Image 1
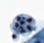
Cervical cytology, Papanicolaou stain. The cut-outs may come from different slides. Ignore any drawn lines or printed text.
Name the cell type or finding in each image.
This shows neutrophil(s).
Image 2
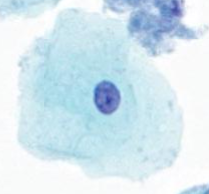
Read as intermediate squamous cell(s).
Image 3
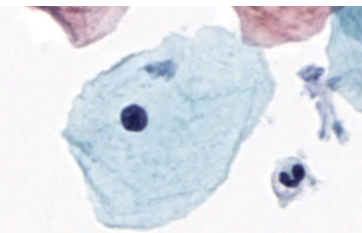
Interpretation: intermediate squamous cell(s).
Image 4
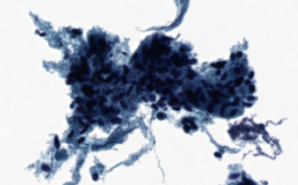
Interpretation: high-grade squamous intraepithelial lesion (HSIL).